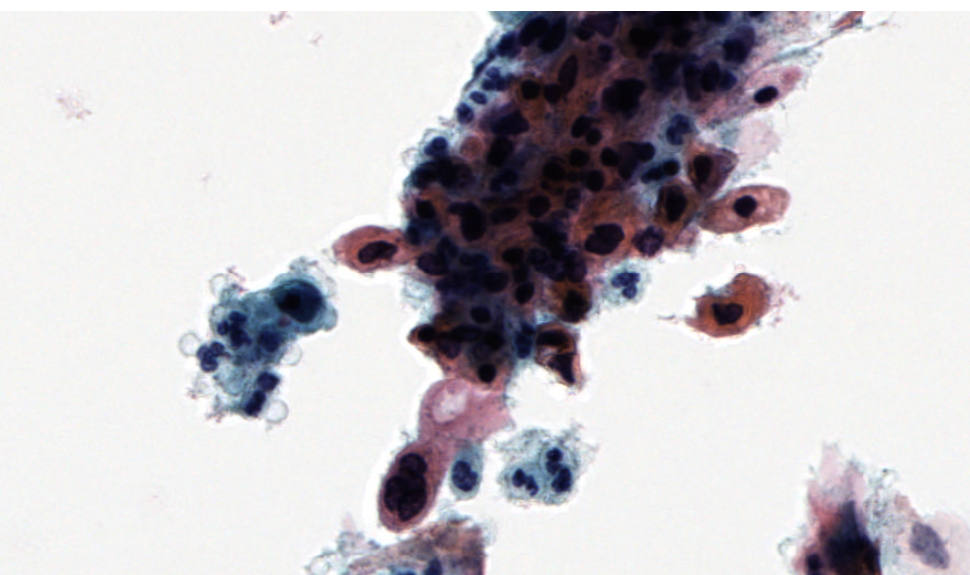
Cervical cytology, Papanicolaou stain.
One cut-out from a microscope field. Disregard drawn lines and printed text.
Read as squamous cell carcinoma.